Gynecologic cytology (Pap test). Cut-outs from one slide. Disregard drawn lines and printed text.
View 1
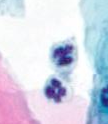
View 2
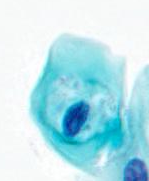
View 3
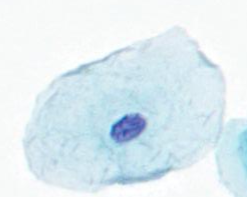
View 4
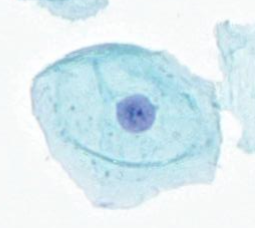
{"view_1": "neutrophil(s)", "view_2": "ASC-US", "view_3": "intermediate squamous cell(s)", "view_4": "intermediate squamous cell(s)"}